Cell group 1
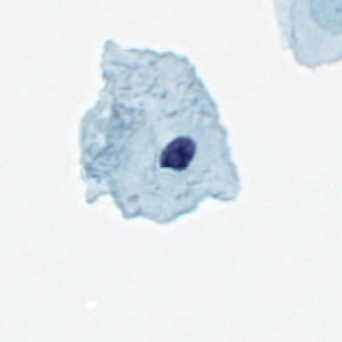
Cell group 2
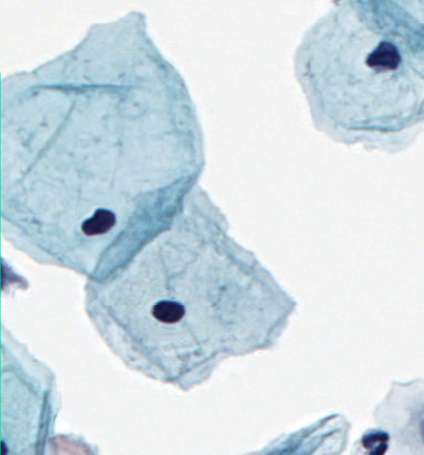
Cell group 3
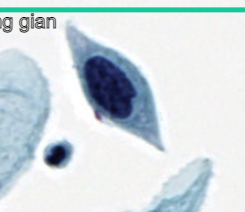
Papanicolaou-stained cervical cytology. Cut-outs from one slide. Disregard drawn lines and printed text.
Cell group 1: intermediate squamous cell(s)
Cell group 2: intermediate squamous cell(s)
Cell group 3: atypical squamous cells, cannot exclude HSIL (ASC-H)